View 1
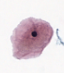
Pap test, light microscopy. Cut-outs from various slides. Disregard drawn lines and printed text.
The finding here is superficial squamous cell(s).
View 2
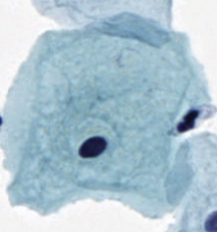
Intermediate squamous cell(s). Category: normal cellular component.